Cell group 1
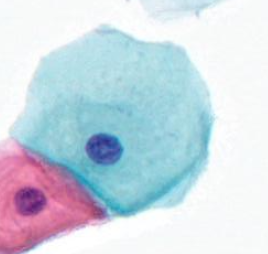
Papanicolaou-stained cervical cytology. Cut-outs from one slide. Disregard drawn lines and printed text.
Intermediate squamous cell(s).
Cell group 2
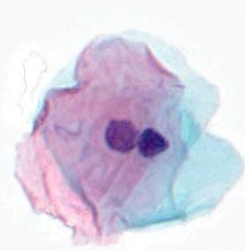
Interpretation: superficial squamous cell(s).
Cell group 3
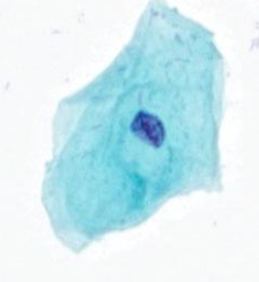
Intermediate squamous cell(s). Category: normal cellular component.